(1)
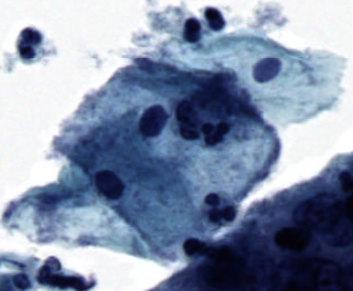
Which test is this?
Pap test, light microscopy.
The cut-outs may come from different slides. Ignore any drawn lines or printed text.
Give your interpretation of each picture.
Seen here: shift in flora suggestive of bacterial vaginosis (category: organism).
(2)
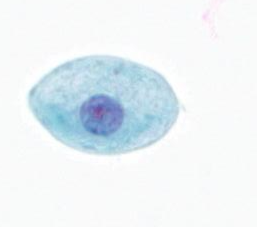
Parabasal cell(s).
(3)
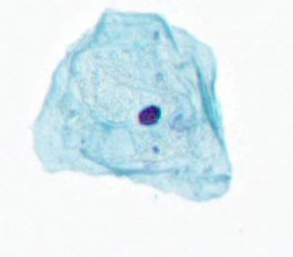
This shows superficial squamous cell(s).